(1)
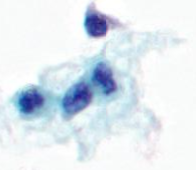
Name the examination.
Gynecologic cytology (Pap test).
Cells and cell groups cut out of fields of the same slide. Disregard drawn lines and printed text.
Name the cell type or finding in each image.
This shows neutrophil(s).
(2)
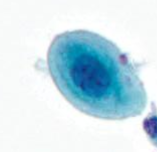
This shows squamous metaplasia.
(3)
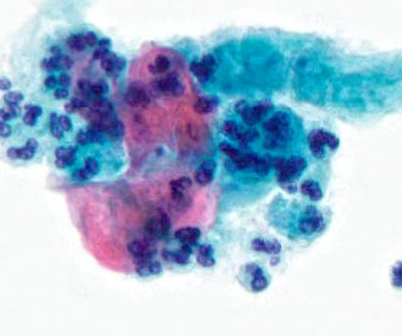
Neutrophil(s).
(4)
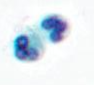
Interpretation: neutrophil(s).
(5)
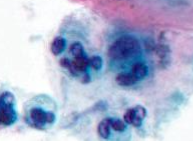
Interpretation: neutrophil(s).
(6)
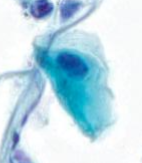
Intermediate squamous cell(s).